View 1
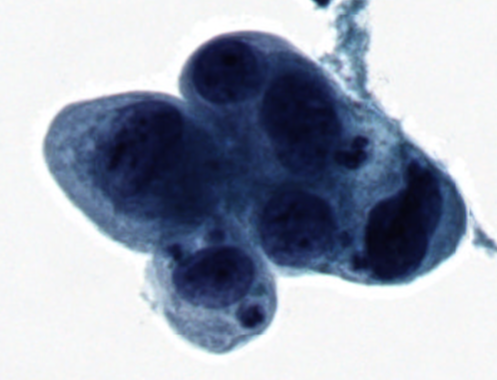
Papanicolaou-stained cervical cytology.
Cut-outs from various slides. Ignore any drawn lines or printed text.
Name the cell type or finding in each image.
Seen here: adenocarcinoma in situ (AIS) (category: epithelial cell abnormality, glandular).
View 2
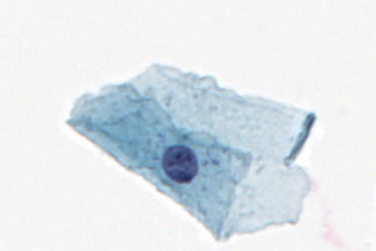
Intermediate squamous cell(s). Category: normal cellular component.
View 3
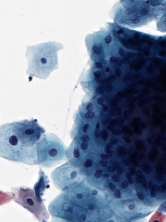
Seen here: fungal organisms morphologically consistent with Candida spp. (category: organism).
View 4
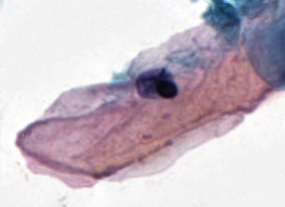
Superficial squamous cell(s).